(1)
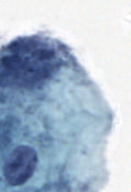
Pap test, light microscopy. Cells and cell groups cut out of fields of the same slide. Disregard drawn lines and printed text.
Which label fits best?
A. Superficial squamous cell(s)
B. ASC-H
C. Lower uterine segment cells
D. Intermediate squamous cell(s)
D. Intermediate squamous cell(s)
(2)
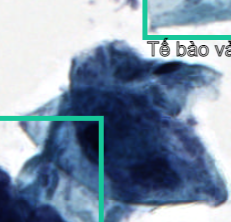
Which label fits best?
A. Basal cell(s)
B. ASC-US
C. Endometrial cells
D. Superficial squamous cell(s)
D. Superficial squamous cell(s)
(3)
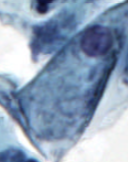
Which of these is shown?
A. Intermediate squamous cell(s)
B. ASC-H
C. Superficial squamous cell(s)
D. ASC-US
A. Intermediate squamous cell(s)